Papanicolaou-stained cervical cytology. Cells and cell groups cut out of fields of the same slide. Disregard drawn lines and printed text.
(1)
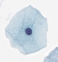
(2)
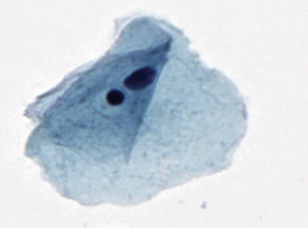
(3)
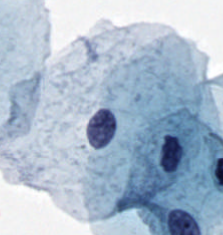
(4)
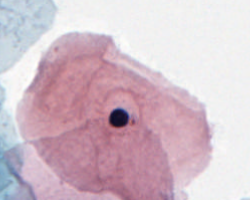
Image 1: intermediate squamous cell(s)
Image 2: intermediate squamous cell(s)
Image 3: intermediate squamous cell(s)
Image 4: superficial squamous cell(s)